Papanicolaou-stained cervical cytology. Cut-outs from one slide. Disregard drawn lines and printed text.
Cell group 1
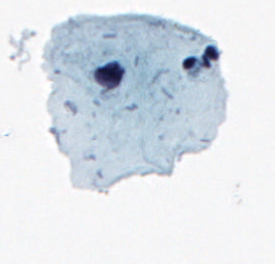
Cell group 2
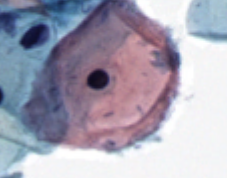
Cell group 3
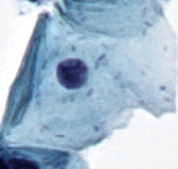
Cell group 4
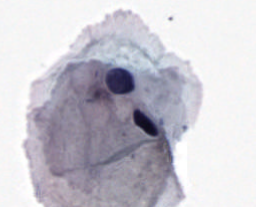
Cell group 1: superficial squamous cell(s)
Cell group 2: superficial squamous cell(s)
Cell group 3: intermediate squamous cell(s)
Cell group 4: superficial squamous cell(s)